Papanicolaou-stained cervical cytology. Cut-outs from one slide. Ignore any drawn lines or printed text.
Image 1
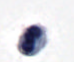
Interpretation: polymorphonuclear neutrophil(s).
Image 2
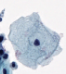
Intermediate squamous cell(s). Category: normal cellular component.
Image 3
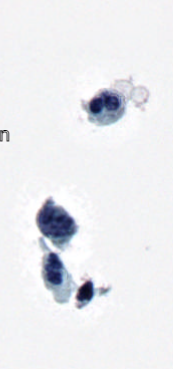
Read as polymorphonuclear neutrophil(s).
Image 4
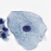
Intermediate squamous cell(s). Category: normal cellular component.
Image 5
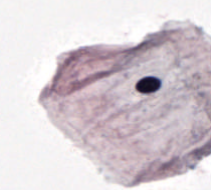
Superficial squamous cell(s).